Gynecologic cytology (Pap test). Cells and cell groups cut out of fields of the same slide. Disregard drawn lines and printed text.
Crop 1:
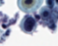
Read as HSIL.
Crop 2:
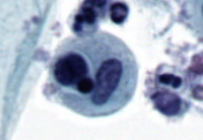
Interpretation: HSIL.
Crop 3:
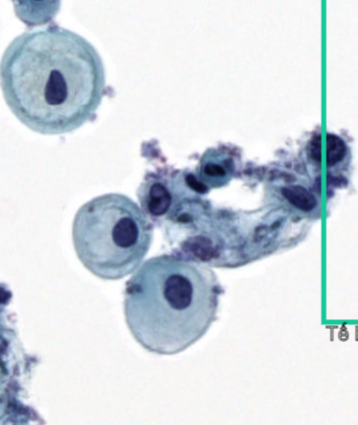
The finding here is parabasal cell(s).
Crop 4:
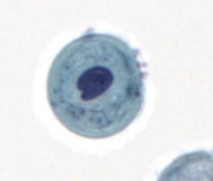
Parabasal cell(s). Category: normal cellular component.
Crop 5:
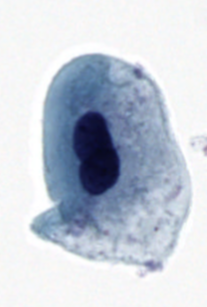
This shows HSIL.